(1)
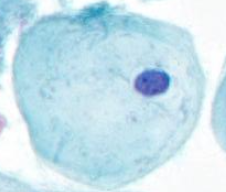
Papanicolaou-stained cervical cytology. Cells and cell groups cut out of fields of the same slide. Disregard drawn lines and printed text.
Seen here: intermediate squamous cell(s) (category: normal cellular component).
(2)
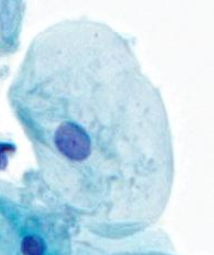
Interpretation: intermediate squamous cell(s).
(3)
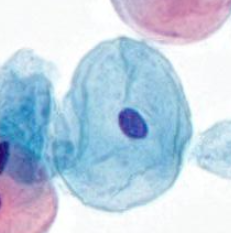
The finding here is intermediate squamous cell(s).
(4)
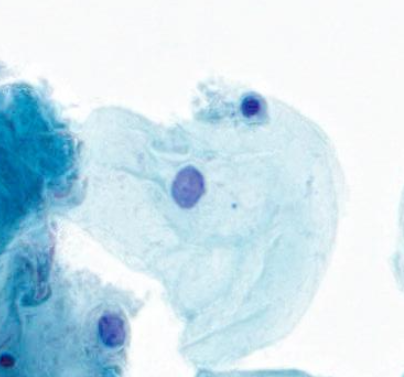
Interpretation: intermediate squamous cell(s).
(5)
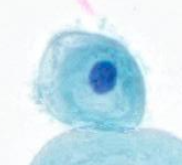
Read as intermediate squamous cell(s).
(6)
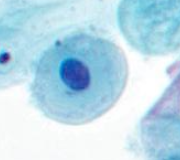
The finding here is parabasal cell(s).
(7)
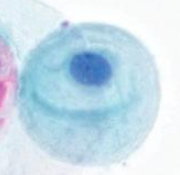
This shows intermediate squamous cell(s).
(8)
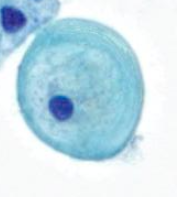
Interpretation: intermediate squamous cell(s).